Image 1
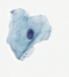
Papanicolaou-stained cervical cytology.
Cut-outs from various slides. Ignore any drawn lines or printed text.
This shows intermediate squamous cell(s).
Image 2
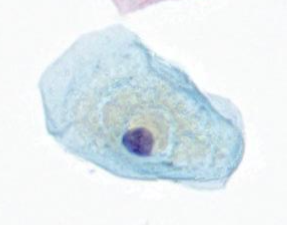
Intermediate squamous cell(s).
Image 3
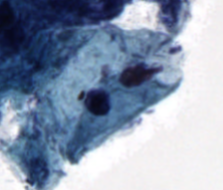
Intermediate squamous cell(s).
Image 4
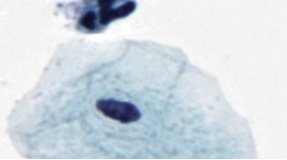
Superficial squamous cell(s). Category: normal cellular component.